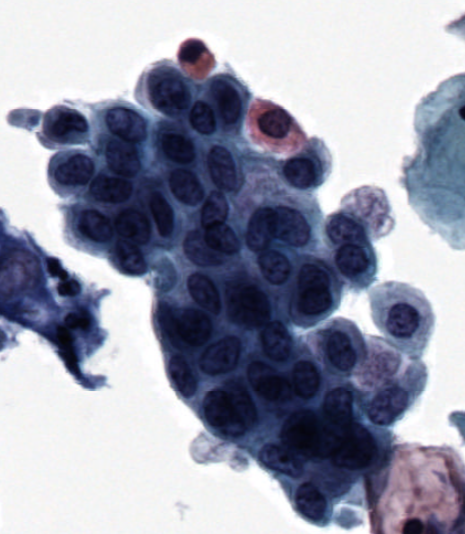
Cervical cytology, Papanicolaou stain.
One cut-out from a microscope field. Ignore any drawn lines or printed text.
{"finding": "HSIL", "category": "epithelial cell abnormality, squamous"}